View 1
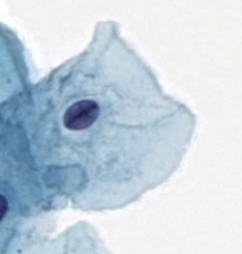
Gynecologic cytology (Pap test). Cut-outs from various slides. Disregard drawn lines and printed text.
Finding: intermediate squamous cell(s)
Category: normal cellular component
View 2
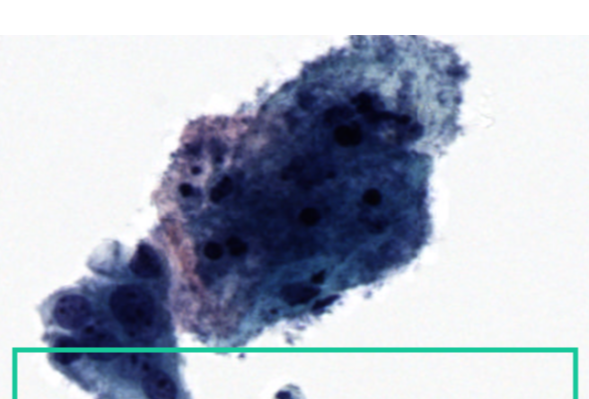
Finding: shift in flora suggestive of bacterial vaginosis
Category: organism
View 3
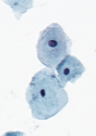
Finding: intermediate squamous cell(s)
Category: normal cellular component
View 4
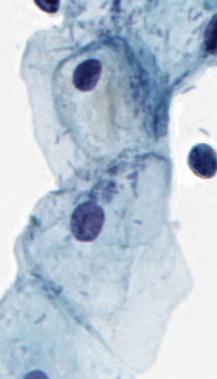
Finding: intermediate squamous cell(s)
Category: normal cellular component
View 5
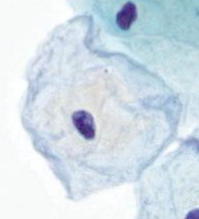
Finding: superficial squamous cell(s)
Category: normal cellular component
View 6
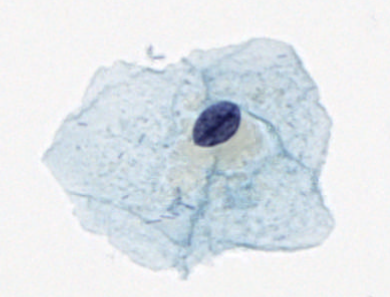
Finding: intermediate squamous cell(s)
Category: normal cellular component
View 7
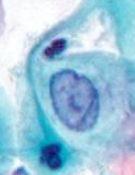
Finding: low-grade squamous intraepithelial lesion (LSIL)
Category: epithelial cell abnormality, squamous
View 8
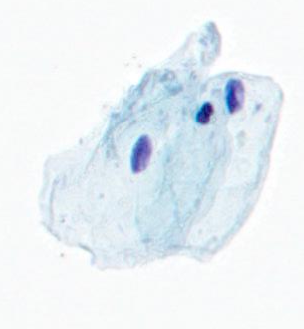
Finding: intermediate squamous cell(s)
Category: normal cellular component